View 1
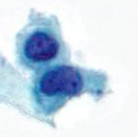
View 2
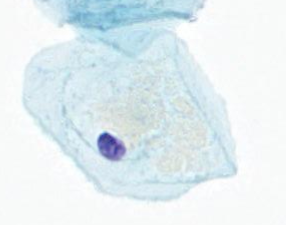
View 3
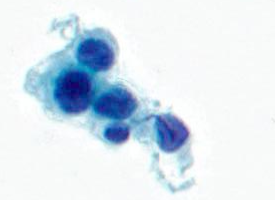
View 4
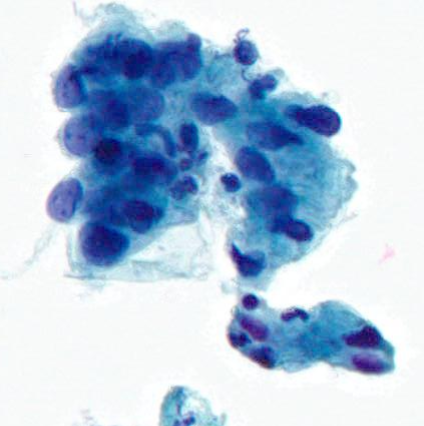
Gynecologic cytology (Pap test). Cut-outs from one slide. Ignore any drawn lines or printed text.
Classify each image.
View 1: atypical glandular cells, not otherwise specified (AGC-NOS)
View 2: intermediate squamous cell(s)
View 3: atypical glandular cells, not otherwise specified (AGC-NOS)
View 4: atypical endocervical cells, favor neoplastic